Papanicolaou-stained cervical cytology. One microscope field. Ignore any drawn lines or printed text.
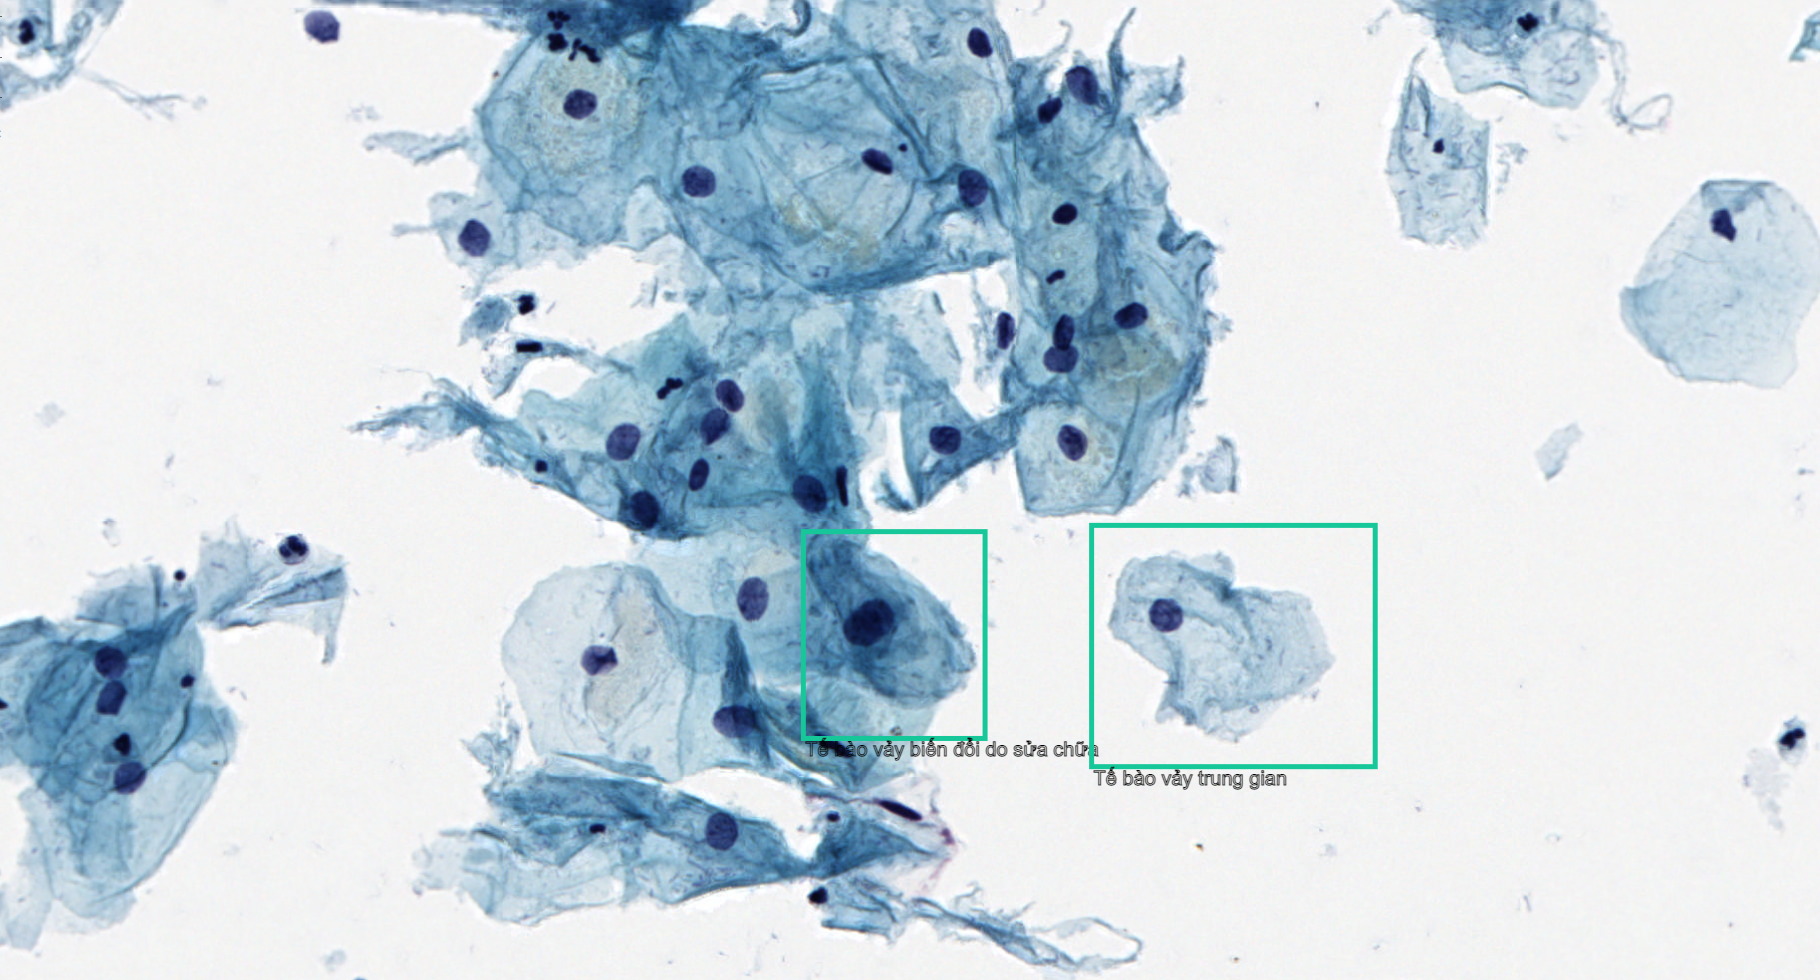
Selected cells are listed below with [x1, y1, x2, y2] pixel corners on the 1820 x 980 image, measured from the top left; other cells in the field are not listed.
1. Lymphocyte(s): [256, 0, 365, 74]
2. Intermediate squamous cell(s): [400, 138, 583, 307]
3. Intermediate squamous cell(s): [474, 535, 718, 790]
4. Intermediate squamous cell(s): [484, 555, 783, 811]
5. Intermediate squamous cell(s): [993, 35, 1283, 525]
6. Intermediate squamous cell(s): [1092, 525, 1375, 767]
7. Superficial squamous cell(s): [1343, 71, 1513, 269]
8. Superficial squamous cell(s): [1593, 161, 1820, 415]